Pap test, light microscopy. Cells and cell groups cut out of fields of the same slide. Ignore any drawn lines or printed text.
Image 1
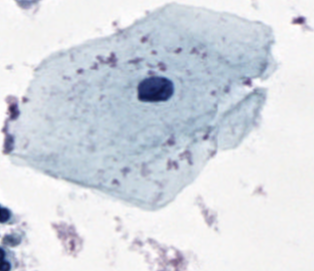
Intermediate squamous cell(s).
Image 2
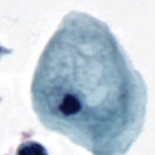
Superficial squamous cell(s). Category: normal cellular component.
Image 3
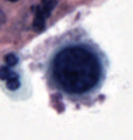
Read as atypical squamous cells, cannot exclude HSIL (ASC-H).
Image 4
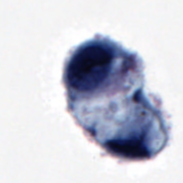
Seen here: atypical squamous cells, cannot exclude HSIL (ASC-H) (category: epithelial cell abnormality, squamous).
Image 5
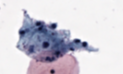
This shows shift in flora suggestive of bacterial vaginosis.